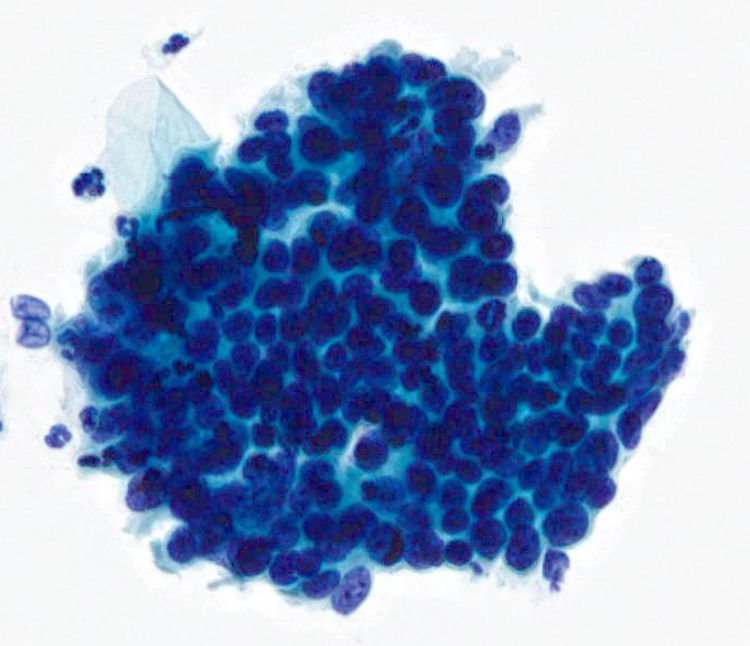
Papanicolaou-stained cervical cytology.
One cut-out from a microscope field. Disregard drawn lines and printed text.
{"finding": "adenocarcinoma in situ", "category": "epithelial cell abnormality, glandular"}